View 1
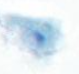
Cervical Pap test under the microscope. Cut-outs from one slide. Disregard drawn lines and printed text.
Trichomonas vaginalis.
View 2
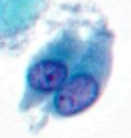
Squamous metaplasia. Category: non-neoplastic finding.